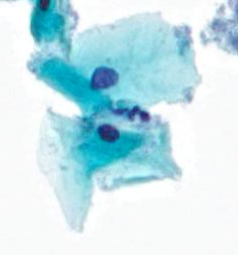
Cervical Pap test under the microscope.
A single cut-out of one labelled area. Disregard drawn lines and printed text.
Read as intermediate squamous cell(s).